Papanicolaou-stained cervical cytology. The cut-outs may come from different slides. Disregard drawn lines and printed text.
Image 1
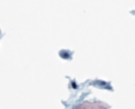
Finding: Trichomonas vaginalis
Category: organism
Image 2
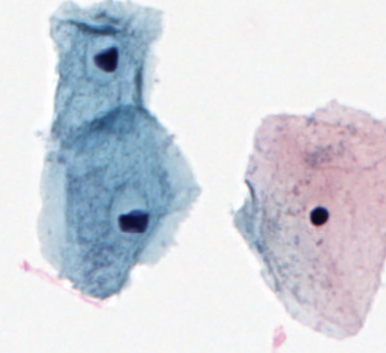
Finding: superficial squamous cell(s)
Category: normal cellular component
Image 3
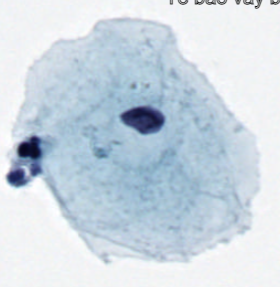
Finding: intermediate squamous cell(s)
Category: normal cellular component